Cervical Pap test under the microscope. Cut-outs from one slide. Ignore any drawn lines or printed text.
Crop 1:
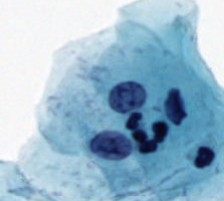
{"finding": "intermediate squamous cell(s)", "category": "normal cellular component"}
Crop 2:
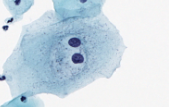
{"finding": "intermediate squamous cell(s)", "category": "normal cellular component"}
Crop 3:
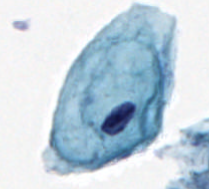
{"finding": "superficial squamous cell(s)", "category": "normal cellular component"}
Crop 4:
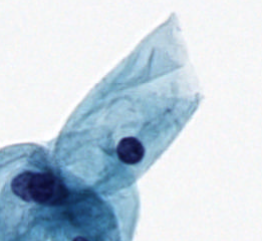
{"finding": "superficial squamous cell(s)", "category": "normal cellular component"}
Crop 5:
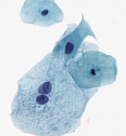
{"finding": "intermediate squamous cell(s)", "category": "normal cellular component"}